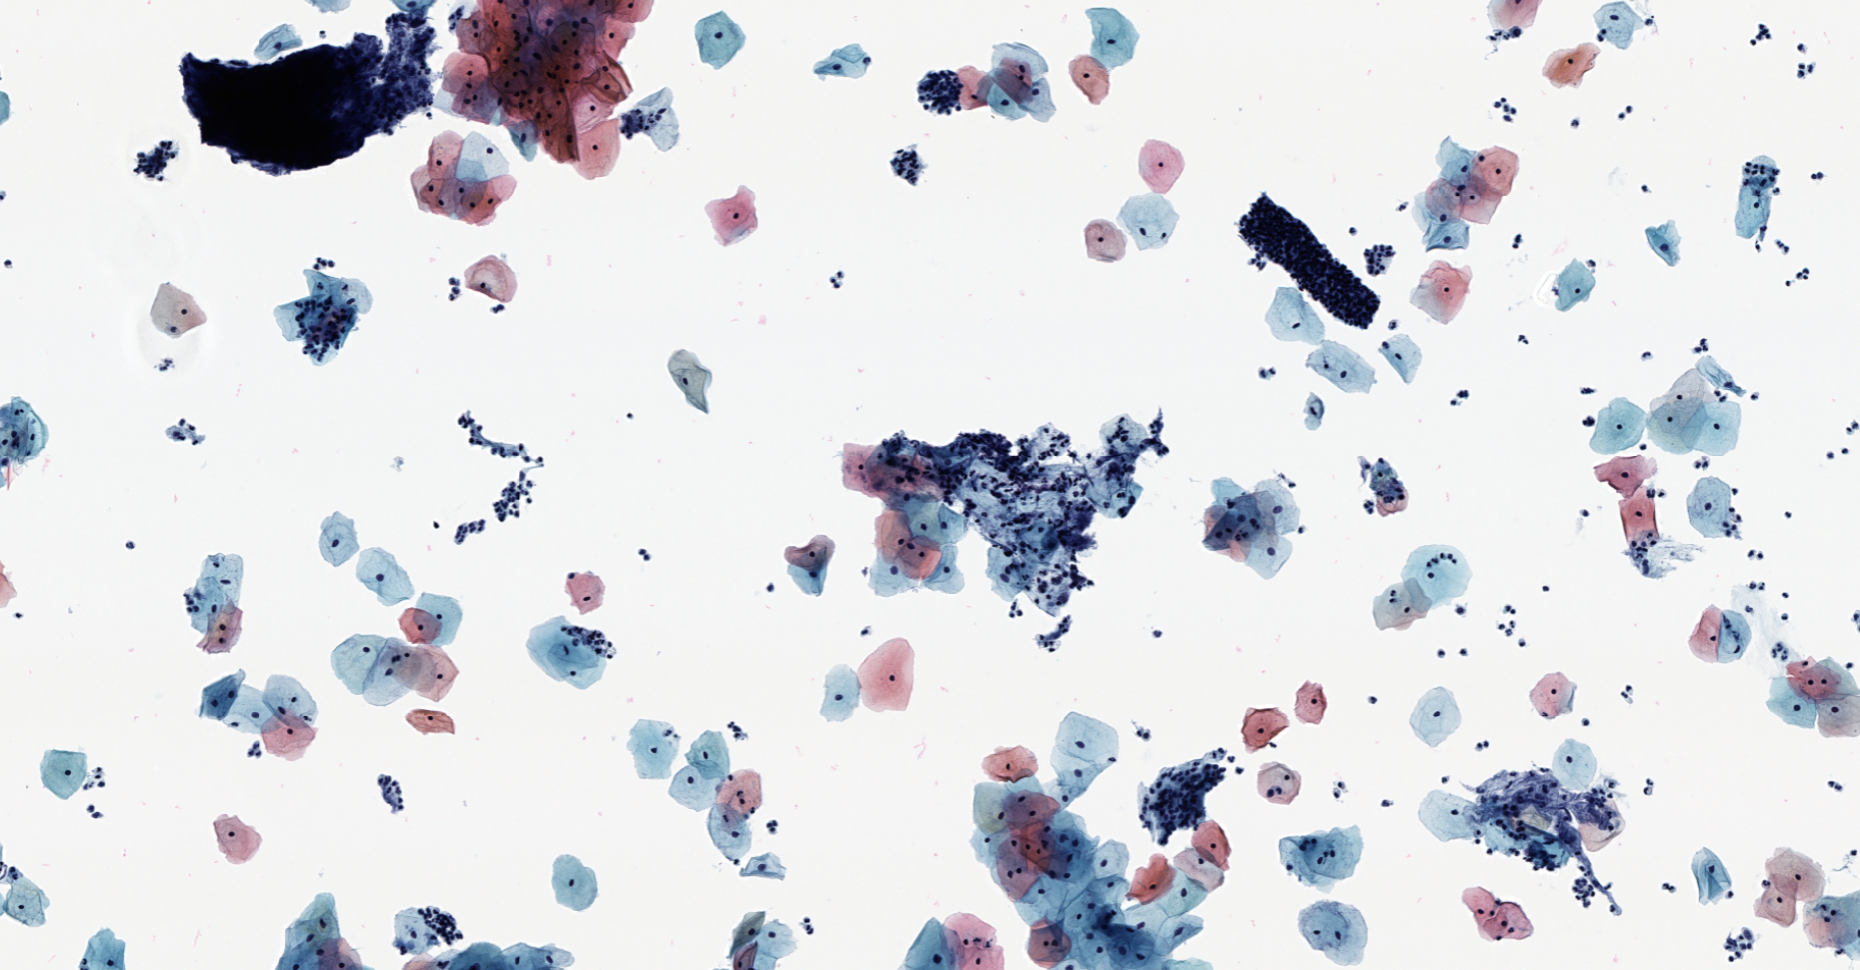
Cervical cytology, Papanicolaou stain.
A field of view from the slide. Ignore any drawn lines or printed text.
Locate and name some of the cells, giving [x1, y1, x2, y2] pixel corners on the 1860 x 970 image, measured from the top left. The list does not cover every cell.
1. Squamous cell(s) with repair: [1022, 521, 1079, 562]